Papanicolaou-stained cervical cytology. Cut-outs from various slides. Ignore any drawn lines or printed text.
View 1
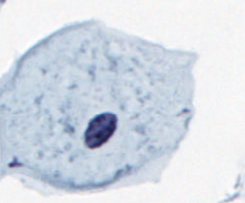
{"finding": "intermediate squamous cell(s)", "category": "normal cellular component"}
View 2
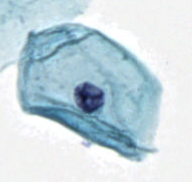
{"finding": "intermediate squamous cell(s)", "category": "normal cellular component"}